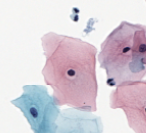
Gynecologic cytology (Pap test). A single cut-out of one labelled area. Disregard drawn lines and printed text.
Superficial squamous cell(s).